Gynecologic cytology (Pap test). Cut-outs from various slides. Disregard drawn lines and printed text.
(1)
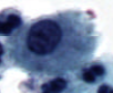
Parabasal cell(s). Category: normal cellular component.
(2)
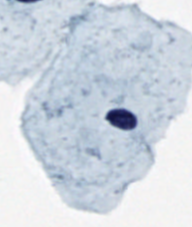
Superficial squamous cell(s).
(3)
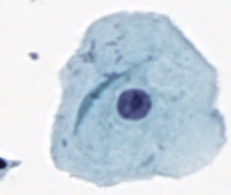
The finding here is intermediate squamous cell(s).